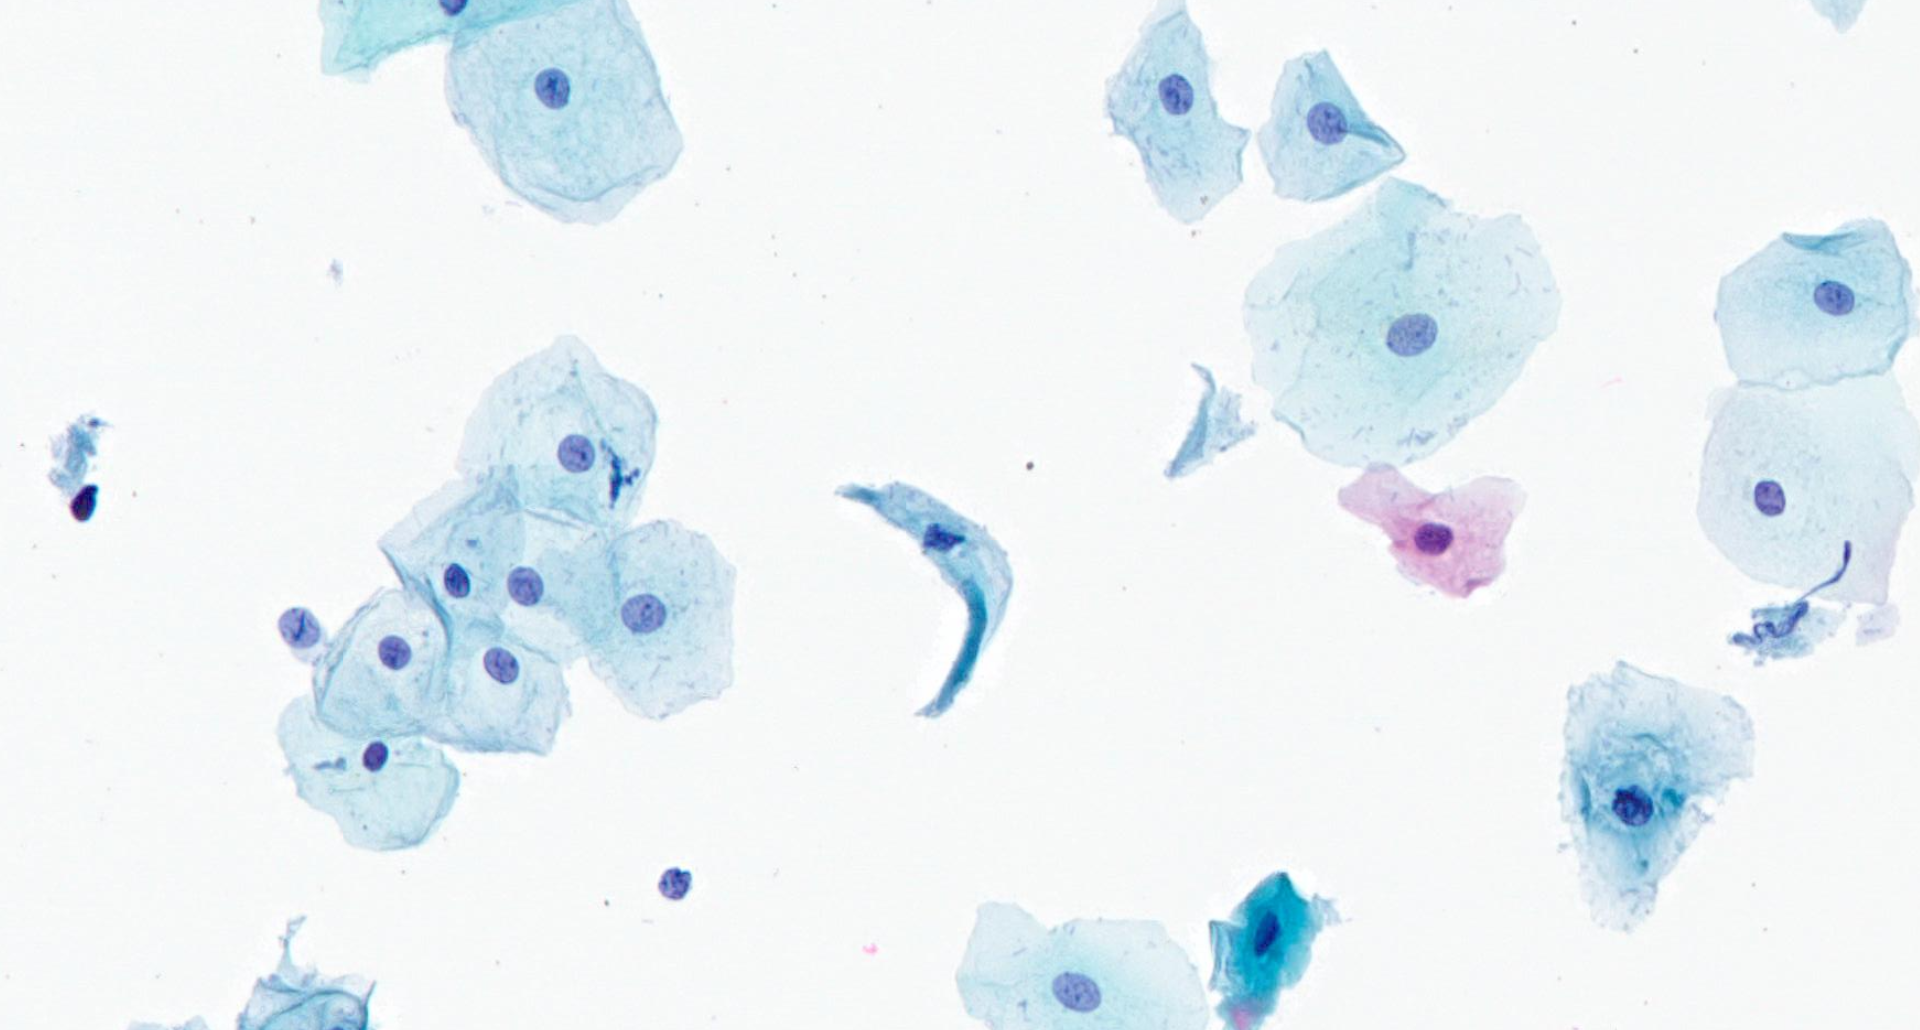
Cervical cytology, Papanicolaou stain.
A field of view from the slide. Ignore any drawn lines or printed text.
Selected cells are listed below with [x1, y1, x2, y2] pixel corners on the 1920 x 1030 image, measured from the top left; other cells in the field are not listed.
- [232, 351, 767, 873]: intermediate squamous cell(s)
- [1074, 0, 1568, 618]: intermediate squamous cell(s)
- [1548, 654, 1775, 945]: intermediate squamous cell(s)
- [1683, 189, 1911, 615]: intermediate squamous cell(s)